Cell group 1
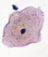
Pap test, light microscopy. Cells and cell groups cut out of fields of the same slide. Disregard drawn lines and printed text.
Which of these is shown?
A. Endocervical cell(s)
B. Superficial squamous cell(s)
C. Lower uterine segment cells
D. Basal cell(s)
B. Superficial squamous cell(s)
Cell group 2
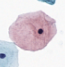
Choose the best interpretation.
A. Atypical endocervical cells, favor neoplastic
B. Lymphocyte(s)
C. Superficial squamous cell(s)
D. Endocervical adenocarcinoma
C. Superficial squamous cell(s)
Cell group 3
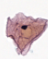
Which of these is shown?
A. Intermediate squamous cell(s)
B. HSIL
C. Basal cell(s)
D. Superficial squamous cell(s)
D. Superficial squamous cell(s)